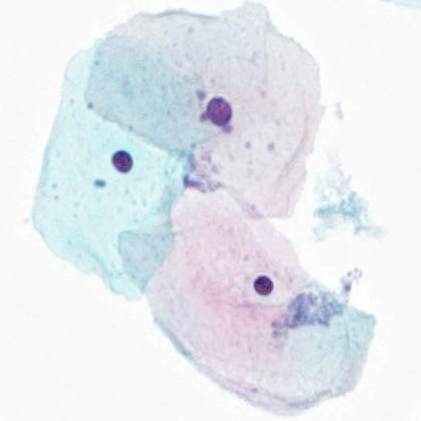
Gynecologic cytology (Pap test).
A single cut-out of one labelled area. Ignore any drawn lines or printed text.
{"finding": "superficial squamous cell(s)", "category": "normal cellular component"}